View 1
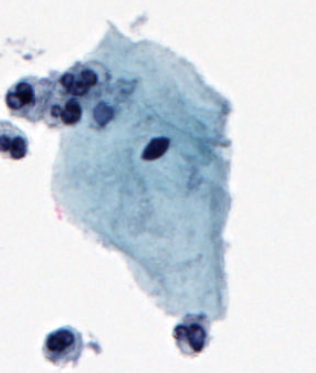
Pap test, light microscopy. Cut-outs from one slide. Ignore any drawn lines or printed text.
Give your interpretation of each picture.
Seen here: superficial squamous cell(s) (category: normal cellular component).
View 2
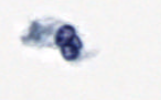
This shows polymorphonuclear neutrophil(s).
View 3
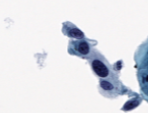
Seen here: ASC-H (category: epithelial cell abnormality, squamous).
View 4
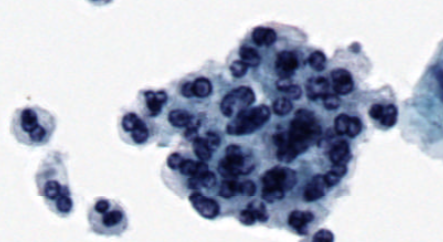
Read as polymorphonuclear neutrophil(s).
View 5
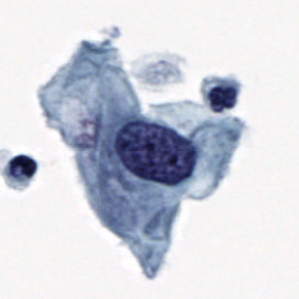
Interpretation: low-grade squamous intraepithelial lesion (LSIL).